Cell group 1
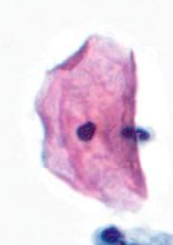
Papanicolaou-stained cervical cytology.
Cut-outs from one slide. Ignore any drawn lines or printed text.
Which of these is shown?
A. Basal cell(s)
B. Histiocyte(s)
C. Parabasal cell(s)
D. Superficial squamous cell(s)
D. Superficial squamous cell(s)
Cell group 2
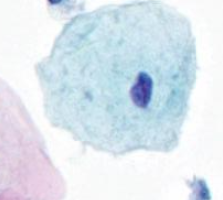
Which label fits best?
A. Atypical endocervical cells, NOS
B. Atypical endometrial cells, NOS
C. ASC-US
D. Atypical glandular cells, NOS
C. ASC-US